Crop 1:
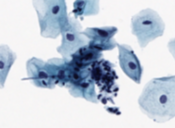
Pap test, light microscopy.
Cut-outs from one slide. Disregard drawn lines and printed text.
The finding here is fungal organisms morphologically consistent with Candida spp.
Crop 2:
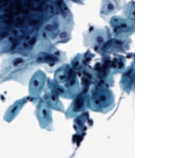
Seen here: fungal organisms morphologically consistent with Candida spp. (category: organism).
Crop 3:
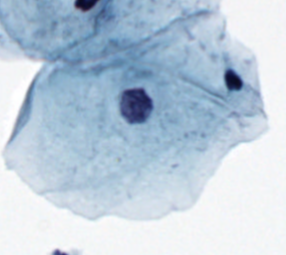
The finding here is intermediate squamous cell(s).
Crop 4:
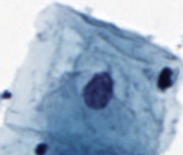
Read as intermediate squamous cell(s).
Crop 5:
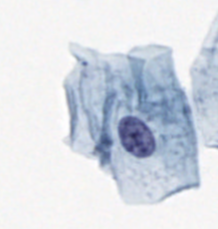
This shows intermediate squamous cell(s).
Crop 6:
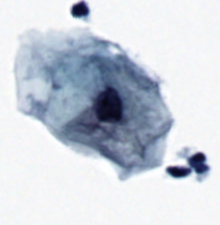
Intermediate squamous cell(s). Category: normal cellular component.